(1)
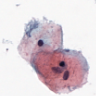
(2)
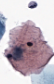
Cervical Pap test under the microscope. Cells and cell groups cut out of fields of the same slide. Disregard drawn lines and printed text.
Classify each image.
Image 1: superficial squamous cell(s)
Image 2: superficial squamous cell(s)